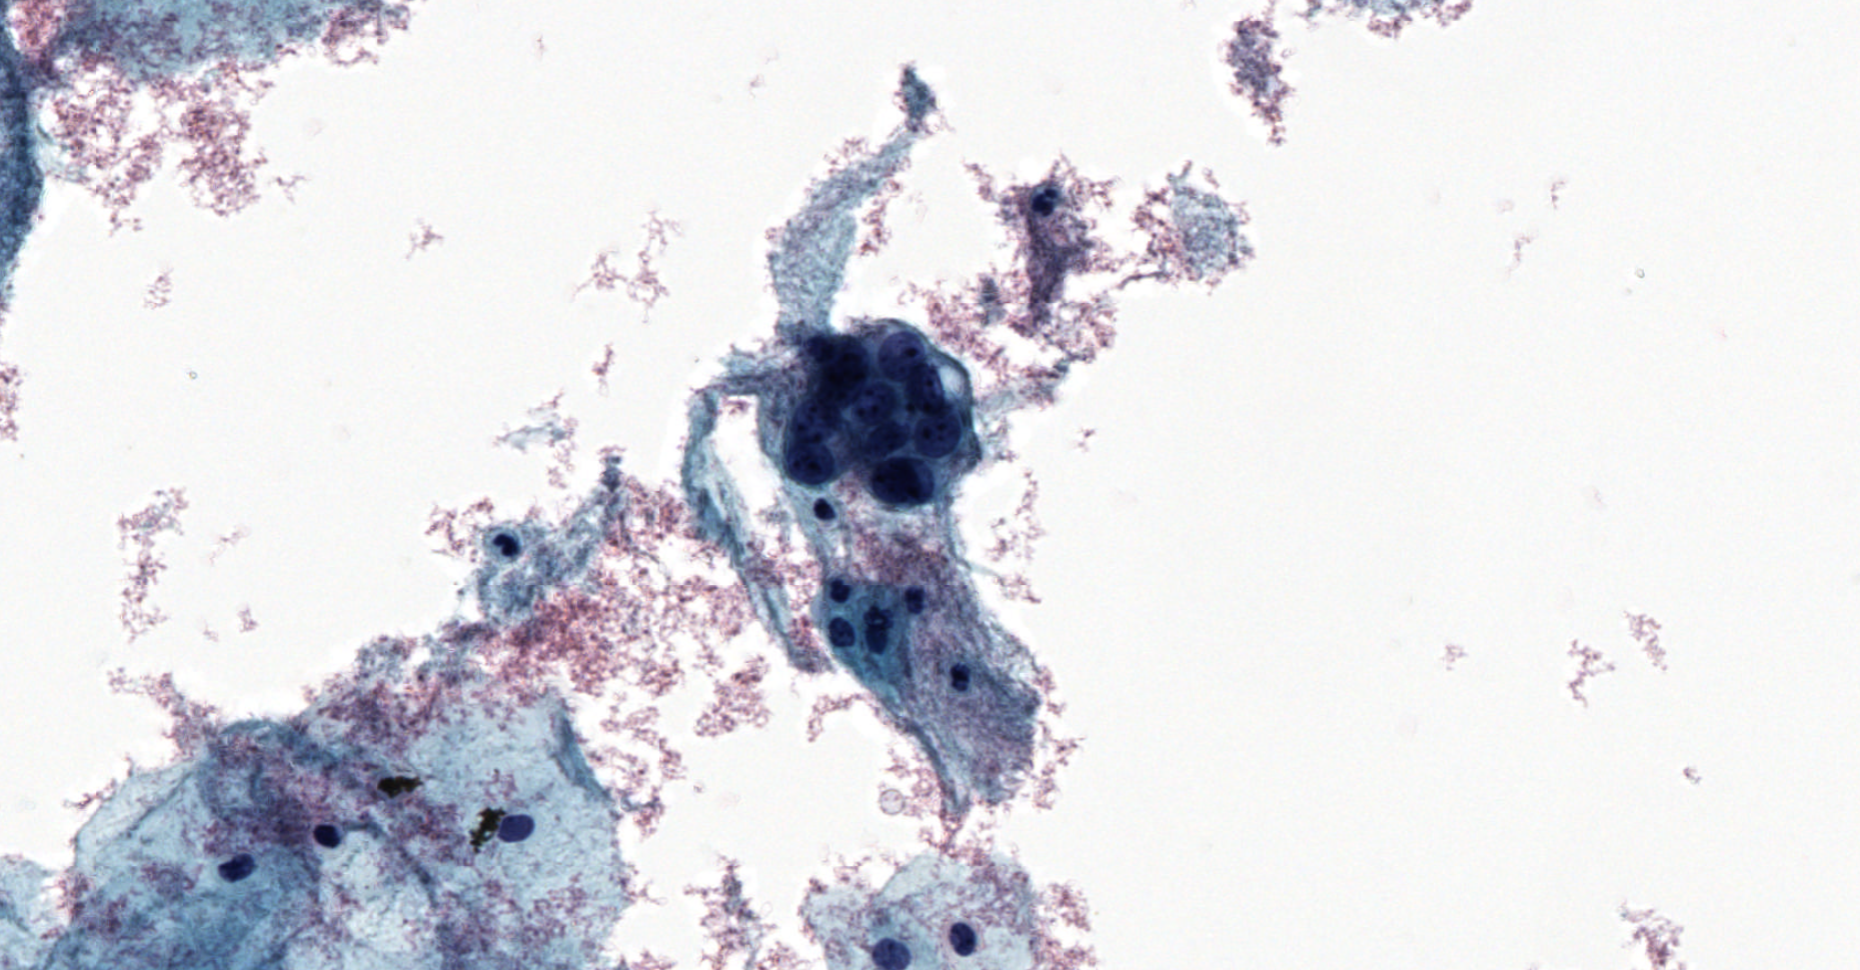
Gynecologic cytology (Pap test).
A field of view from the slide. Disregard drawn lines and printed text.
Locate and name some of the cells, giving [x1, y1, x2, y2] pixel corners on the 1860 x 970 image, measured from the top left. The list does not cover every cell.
1. Intermediate squamous cell(s): [46, 635, 673, 970]
2. Endocervical adenocarcinoma: [711, 257, 1017, 531]
3. Intermediate squamous cell(s): [767, 574, 1108, 768]
4. Intermediate squamous cell(s): [793, 847, 1075, 970]